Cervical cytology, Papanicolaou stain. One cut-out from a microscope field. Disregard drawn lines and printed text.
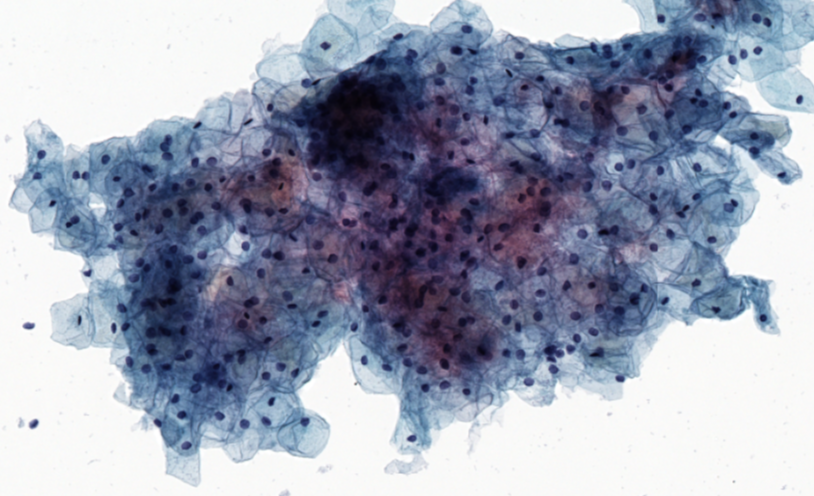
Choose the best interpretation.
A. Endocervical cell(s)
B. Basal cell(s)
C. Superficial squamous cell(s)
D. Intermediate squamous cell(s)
C. Superficial squamous cell(s)